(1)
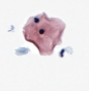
Papanicolaou-stained cervical cytology.
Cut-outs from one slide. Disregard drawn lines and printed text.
Finding: superficial squamous cell(s)
Category: normal cellular component
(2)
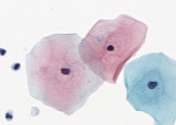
Finding: superficial squamous cell(s)
Category: normal cellular component
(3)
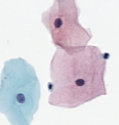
Finding: superficial squamous cell(s)
Category: normal cellular component
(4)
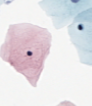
Finding: superficial squamous cell(s)
Category: normal cellular component